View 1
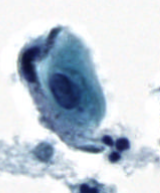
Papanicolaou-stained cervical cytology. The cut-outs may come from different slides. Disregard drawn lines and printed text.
Parabasal cell(s). Category: normal cellular component.
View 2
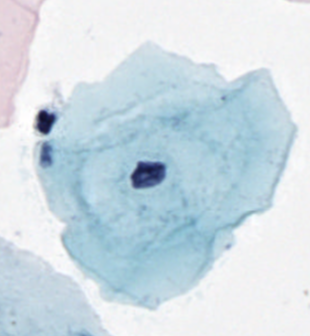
This shows intermediate squamous cell(s).
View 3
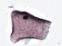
Interpretation: superficial squamous cell(s).
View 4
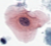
This shows intermediate squamous cell(s).
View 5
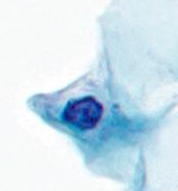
Low-grade squamous intraepithelial lesion (LSIL).